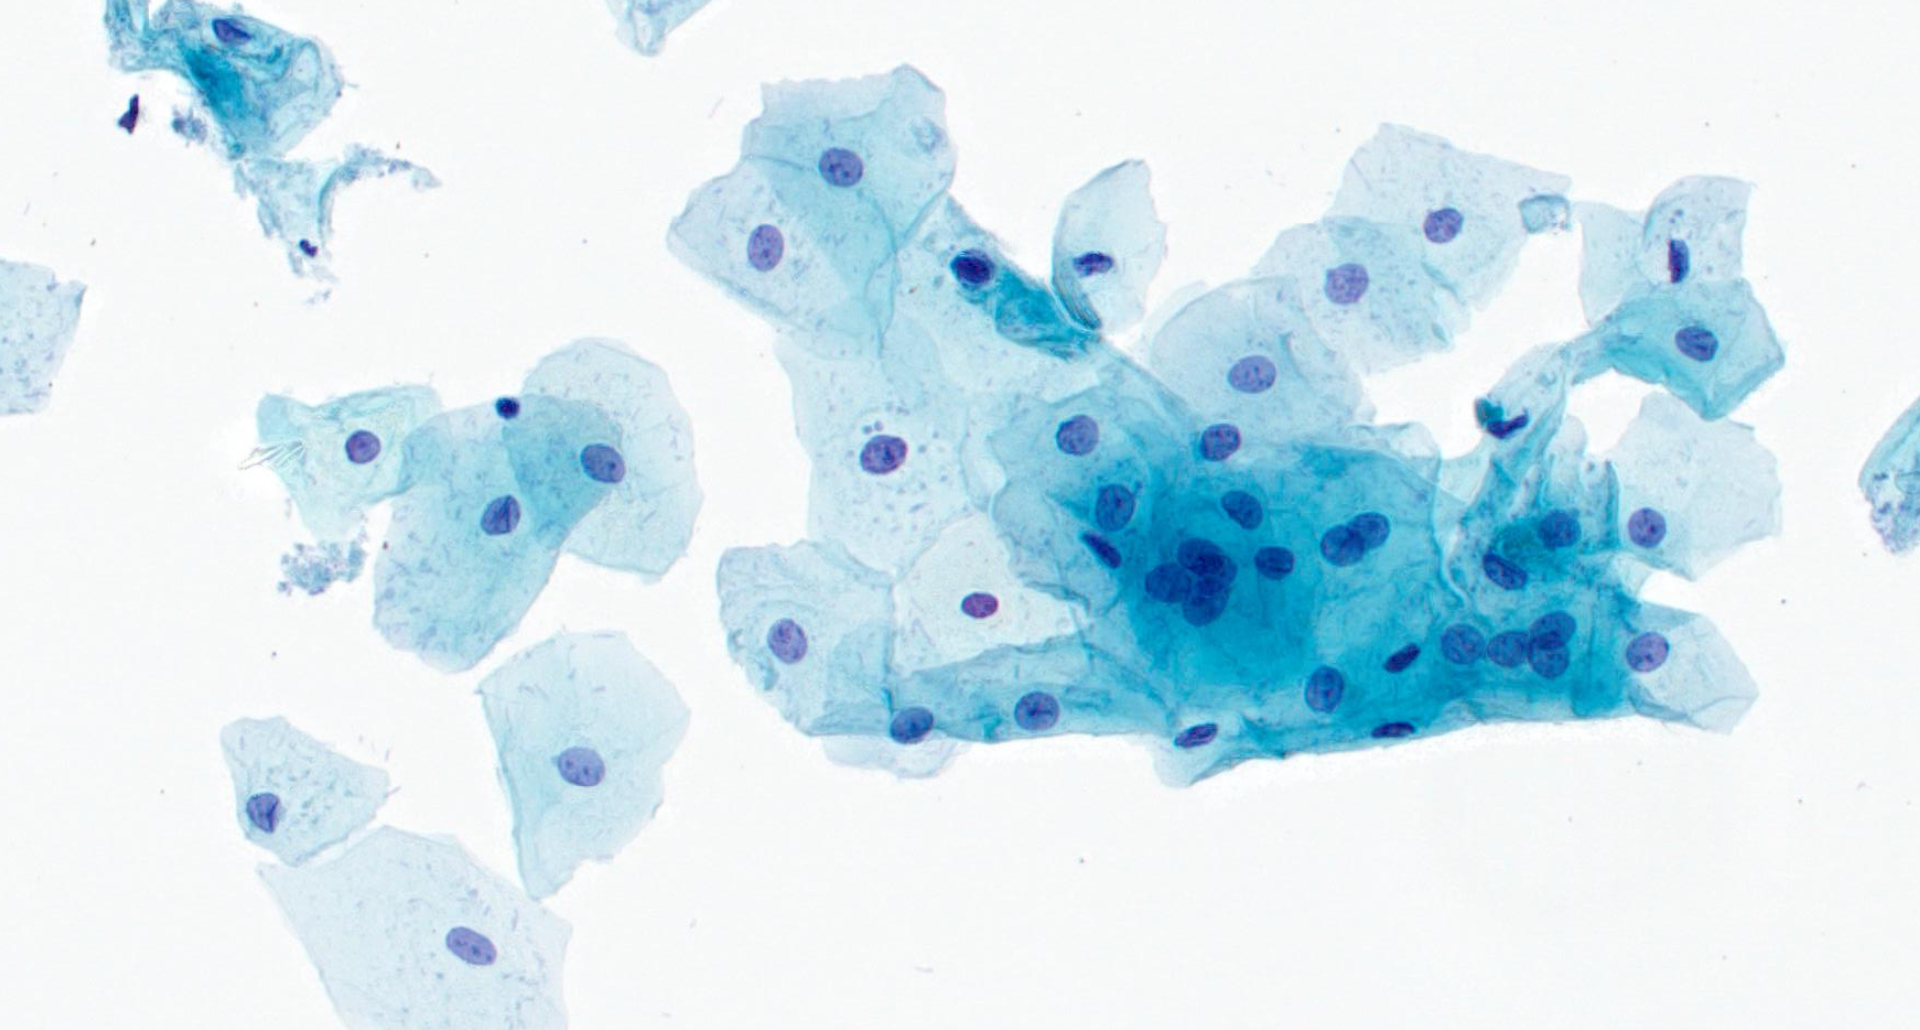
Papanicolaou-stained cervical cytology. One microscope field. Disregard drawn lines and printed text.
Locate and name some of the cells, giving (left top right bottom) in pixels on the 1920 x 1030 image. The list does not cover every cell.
Intermediate squamous cell(s) at (192 706 417 888)
Intermediate squamous cell(s) at (243 333 715 681)
Intermediate squamous cell(s) at (462 609 701 918)
Intermediate squamous cell(s) at (650 42 1845 816)